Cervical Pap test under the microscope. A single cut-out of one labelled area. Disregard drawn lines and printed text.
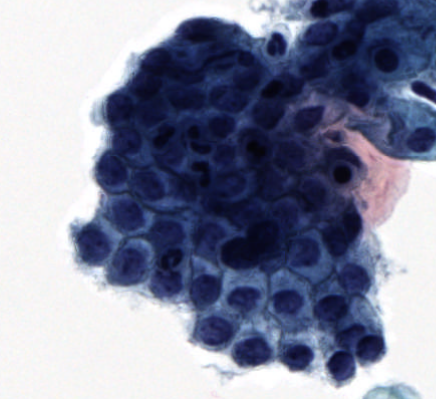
Endocervical glandular cell(s).